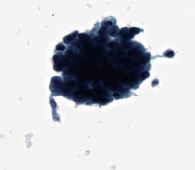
Cervical Pap test under the microscope.
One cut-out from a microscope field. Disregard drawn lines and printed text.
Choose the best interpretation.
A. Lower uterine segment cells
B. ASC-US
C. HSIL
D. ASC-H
C. HSIL